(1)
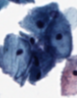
Cervical cytology, Papanicolaou stain.
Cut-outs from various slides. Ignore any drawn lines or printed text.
Gardnerella vaginalis. Category: organism.
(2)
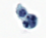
Interpretation: neutrophil(s).
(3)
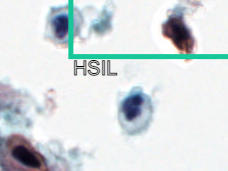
The finding here is neutrophil(s).
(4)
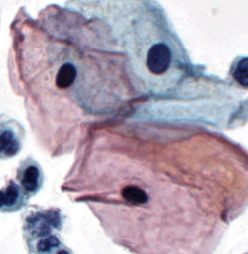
Interpretation: superficial squamous cell(s).
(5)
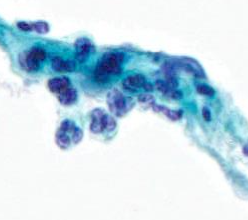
Interpretation: neutrophil(s).